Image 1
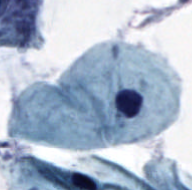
Pap test, light microscopy.
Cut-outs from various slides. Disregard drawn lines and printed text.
{"finding": "intermediate squamous cell(s)", "category": "normal cellular component"}
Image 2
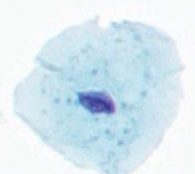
{"finding": "intermediate squamous cell(s)", "category": "normal cellular component"}
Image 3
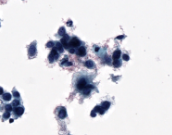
{"finding": "squamous cell carcinoma", "category": "epithelial cell abnormality, squamous"}
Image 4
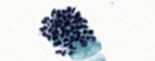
{"finding": "neutrophil(s)"}
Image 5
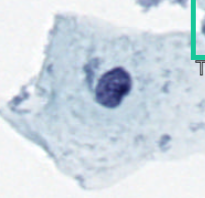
{"finding": "intermediate squamous cell(s)", "category": "normal cellular component"}